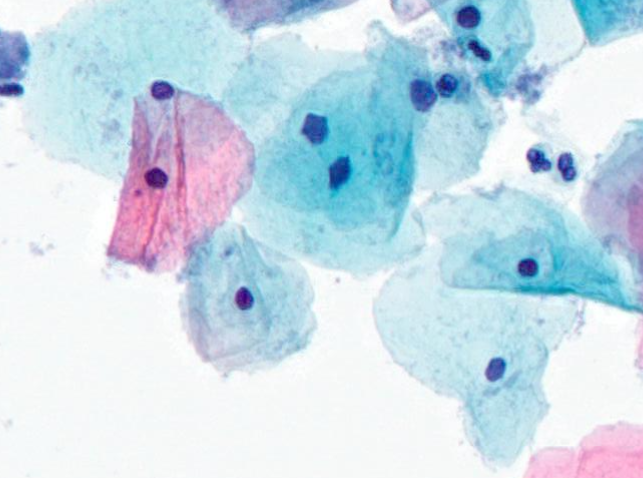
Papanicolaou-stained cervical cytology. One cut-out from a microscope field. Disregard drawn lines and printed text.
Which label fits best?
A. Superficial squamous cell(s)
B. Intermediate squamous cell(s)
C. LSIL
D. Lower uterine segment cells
A. Superficial squamous cell(s)